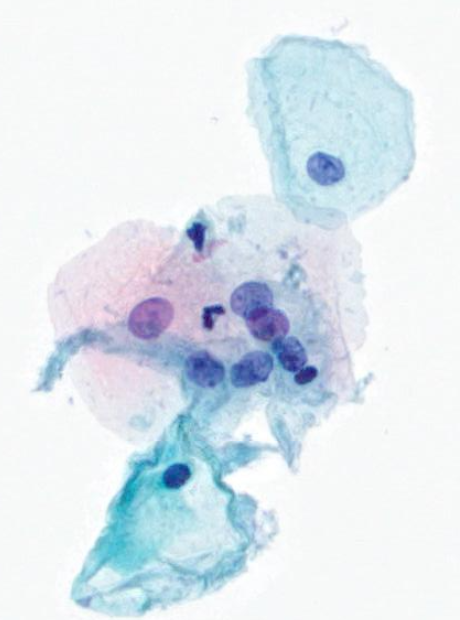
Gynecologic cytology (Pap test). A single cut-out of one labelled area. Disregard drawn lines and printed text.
{"finding": "intermediate squamous cell(s)", "category": "normal cellular component"}